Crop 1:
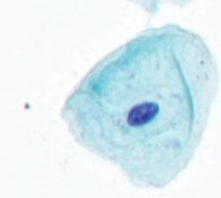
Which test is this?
Cervical cytology, Papanicolaou stain.
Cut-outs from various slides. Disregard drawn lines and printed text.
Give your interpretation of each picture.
Interpretation: intermediate squamous cell(s).
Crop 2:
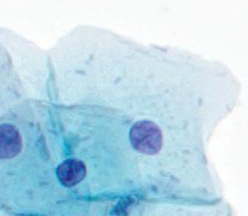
The finding here is intermediate squamous cell(s).
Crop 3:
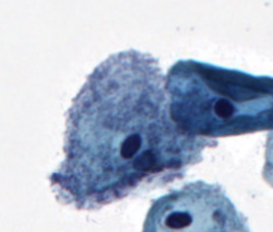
Read as Gardnerella vaginalis (shift in flora suggestive of bacterial vaginosis).